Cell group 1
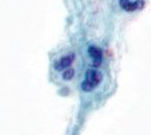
Cervical cytology, Papanicolaou stain.
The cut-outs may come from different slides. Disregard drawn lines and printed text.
Neutrophil(s).
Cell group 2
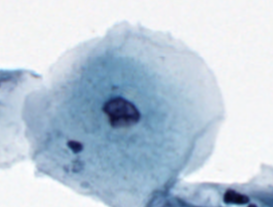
Read as intermediate squamous cell(s).
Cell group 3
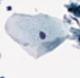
Interpretation: intermediate squamous cell(s).
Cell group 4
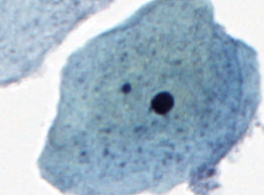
Superficial squamous cell(s). Category: normal cellular component.